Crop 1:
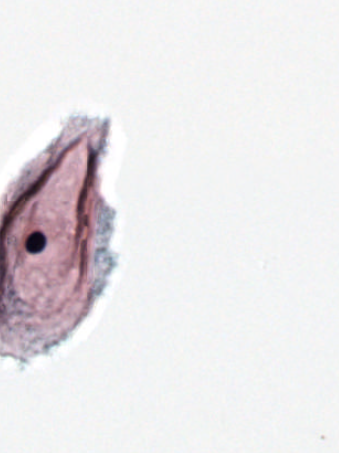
Cervical cytology, Papanicolaou stain.
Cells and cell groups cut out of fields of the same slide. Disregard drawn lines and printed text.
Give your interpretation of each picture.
Superficial squamous cell(s).
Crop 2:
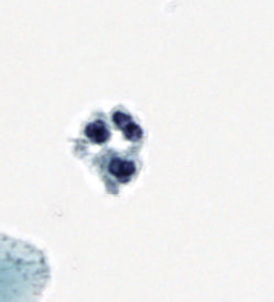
Interpretation: neutrophil(s).
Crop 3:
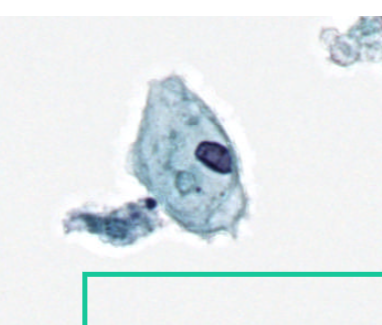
Seen here: intermediate squamous cell(s) (category: normal cellular component).
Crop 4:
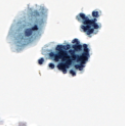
Neutrophil(s).
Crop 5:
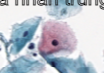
Superficial squamous cell(s).
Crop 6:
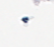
Interpretation: neutrophil(s).